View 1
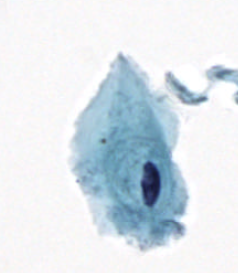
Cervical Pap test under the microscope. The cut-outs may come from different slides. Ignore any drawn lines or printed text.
Seen here: intermediate squamous cell(s) (category: normal cellular component).
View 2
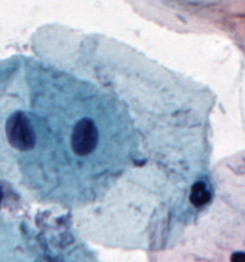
Interpretation: intermediate squamous cell(s).
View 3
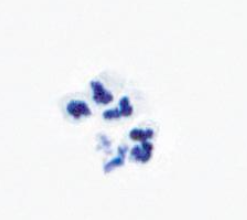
Interpretation: polymorphonuclear neutrophil(s).
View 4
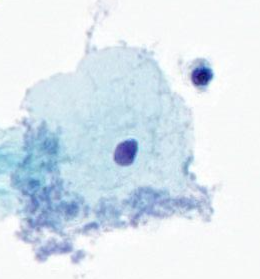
Seen here: intermediate squamous cell(s) (category: normal cellular component).
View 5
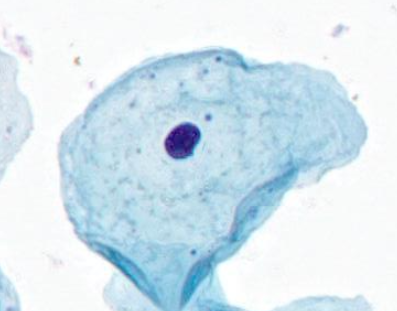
Interpretation: superficial squamous cell(s).